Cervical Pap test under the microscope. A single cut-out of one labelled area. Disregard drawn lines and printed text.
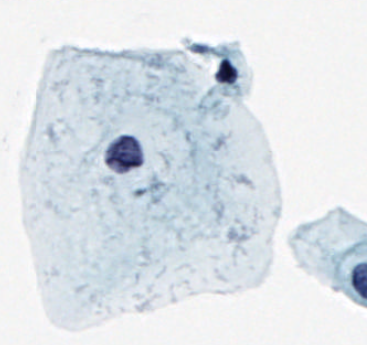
Finding: intermediate squamous cell(s)
Category: normal cellular component